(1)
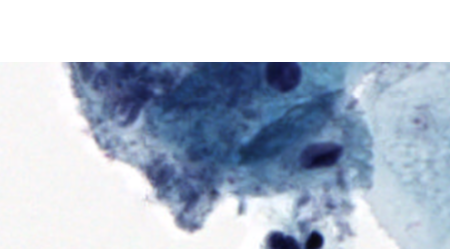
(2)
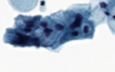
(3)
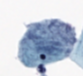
Papanicolaou-stained cervical cytology.
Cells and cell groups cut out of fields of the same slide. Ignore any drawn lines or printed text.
Image 1: Gardnerella vaginalis
Image 2: Gardnerella vaginalis
Image 3: Gardnerella vaginalis